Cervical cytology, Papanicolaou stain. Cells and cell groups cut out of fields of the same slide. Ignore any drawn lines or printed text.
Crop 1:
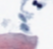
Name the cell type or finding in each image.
Trichomonas vaginalis.
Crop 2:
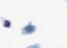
Read as Trichomonas vaginalis.
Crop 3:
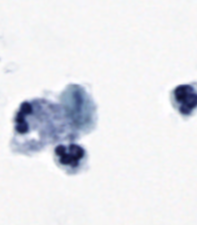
This shows Trichomonas vaginalis.
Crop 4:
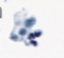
This shows Trichomonas vaginalis.